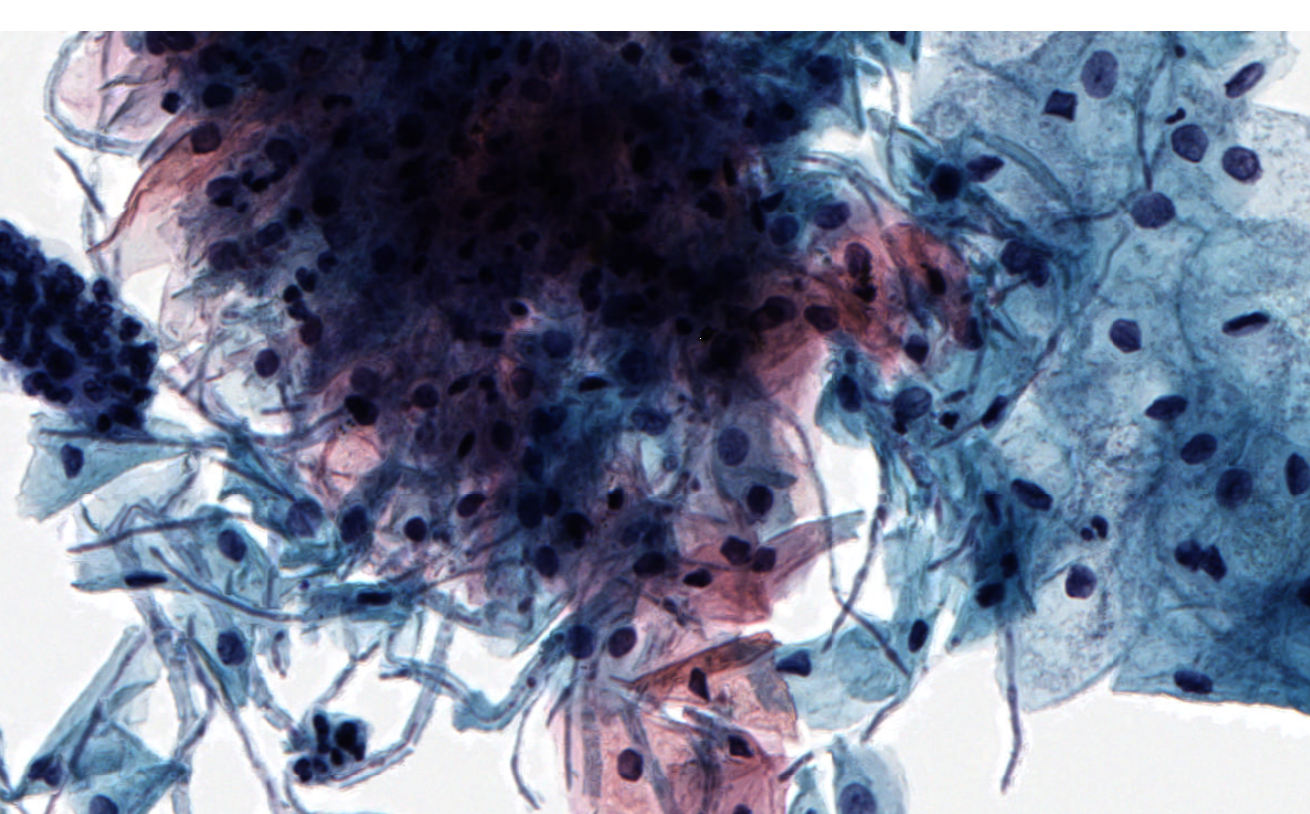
Pap test, light microscopy.
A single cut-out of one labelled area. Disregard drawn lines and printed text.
Interpretation: Candida spp.